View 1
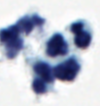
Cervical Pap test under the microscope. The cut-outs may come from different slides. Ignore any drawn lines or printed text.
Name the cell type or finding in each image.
Neutrophil(s).
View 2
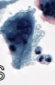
This shows low-grade squamous intraepithelial lesion (LSIL).
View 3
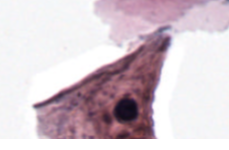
Interpretation: superficial squamous cell(s).
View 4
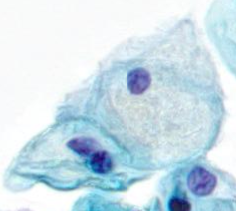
This shows ASC-US.